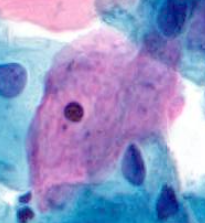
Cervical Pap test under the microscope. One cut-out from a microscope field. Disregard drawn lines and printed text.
Superficial squamous cell(s).